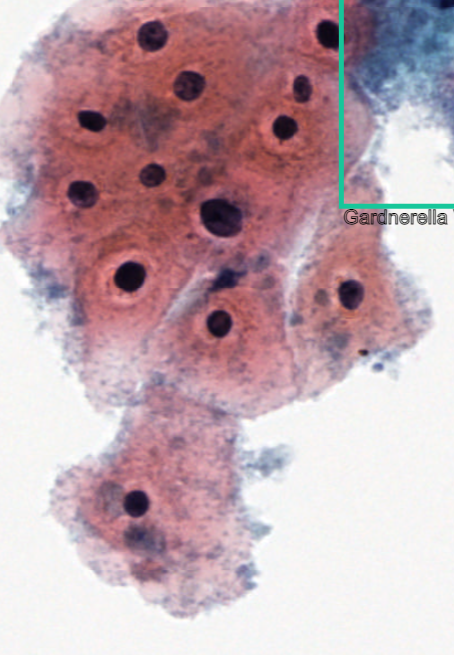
Pap test, light microscopy.
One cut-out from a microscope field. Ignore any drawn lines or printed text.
Shift in flora suggestive of bacterial vaginosis.